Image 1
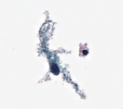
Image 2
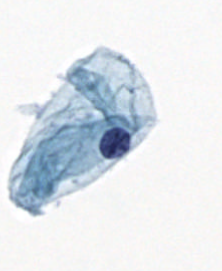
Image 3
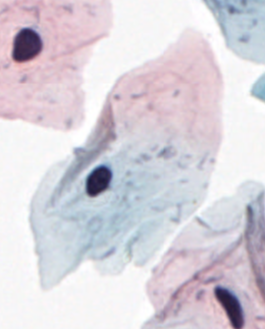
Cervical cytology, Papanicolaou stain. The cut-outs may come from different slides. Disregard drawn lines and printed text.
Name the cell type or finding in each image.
Image 1: atypical glandular cells, not otherwise specified (AGC-NOS)
Image 2: intermediate squamous cell(s)
Image 3: superficial squamous cell(s)